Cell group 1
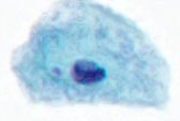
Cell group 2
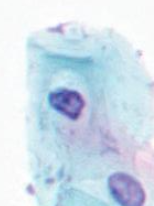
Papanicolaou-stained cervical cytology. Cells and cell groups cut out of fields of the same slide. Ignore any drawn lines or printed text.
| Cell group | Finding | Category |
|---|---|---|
| 1 | superficial squamous cell(s) | normal cellular component |
| 2 | superficial squamous cell(s) | normal cellular component |